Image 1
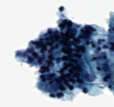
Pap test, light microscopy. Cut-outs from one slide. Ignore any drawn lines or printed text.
Neutrophil(s).
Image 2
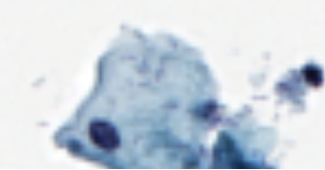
Intermediate squamous cell(s). Category: normal cellular component.
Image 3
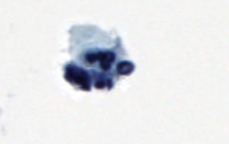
This shows neutrophil(s).
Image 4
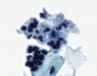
This shows neutrophil(s).
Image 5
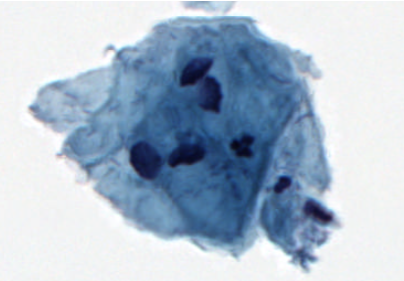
Interpretation: intermediate squamous cell(s).
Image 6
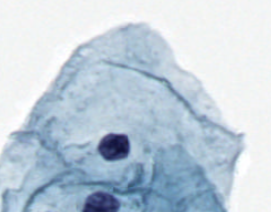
Read as intermediate squamous cell(s).